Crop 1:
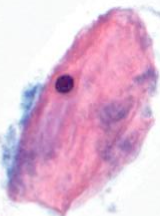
Pap test, light microscopy.
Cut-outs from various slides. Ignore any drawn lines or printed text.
The finding here is superficial squamous cell(s).
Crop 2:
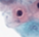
This shows squamous cell(s) with a perinuclear halo.
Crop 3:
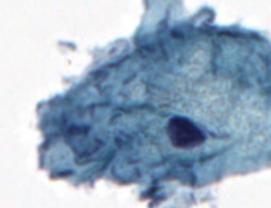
Superficial squamous cell(s).
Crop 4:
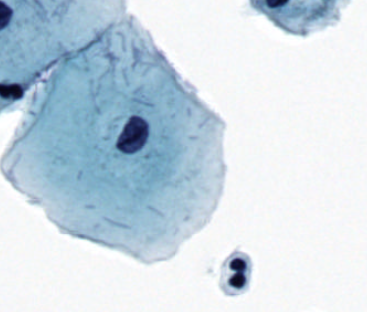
This shows intermediate squamous cell(s).
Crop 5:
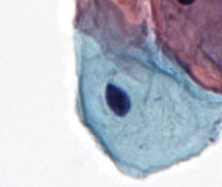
Superficial squamous cell(s). Category: normal cellular component.